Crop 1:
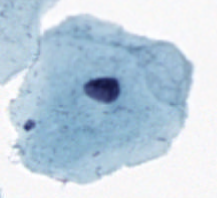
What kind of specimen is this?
Gynecologic cytology (Pap test).
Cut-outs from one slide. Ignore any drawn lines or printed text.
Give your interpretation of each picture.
This shows intermediate squamous cell(s).
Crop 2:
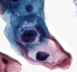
Read as LSIL.
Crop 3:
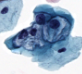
Interpretation: LSIL.
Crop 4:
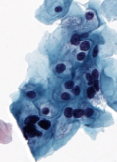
Interpretation: LSIL.
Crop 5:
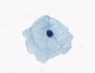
This shows intermediate squamous cell(s).
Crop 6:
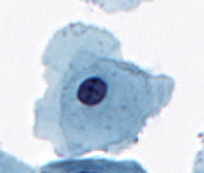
Seen here: intermediate squamous cell(s) (category: normal cellular component).
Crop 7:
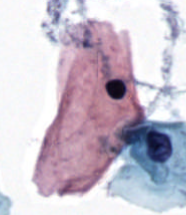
This shows superficial squamous cell(s).
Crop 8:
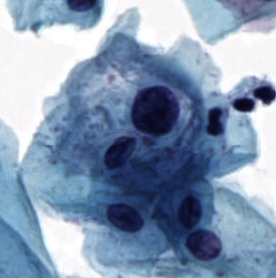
The finding here is LSIL.